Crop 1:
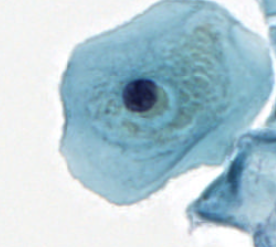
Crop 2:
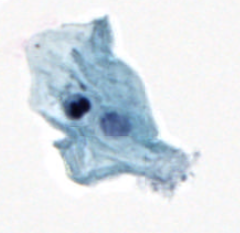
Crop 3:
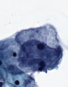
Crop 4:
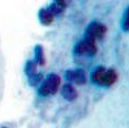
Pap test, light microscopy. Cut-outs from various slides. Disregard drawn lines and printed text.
Crop 1: intermediate squamous cell(s)
Crop 2: intermediate squamous cell(s)
Crop 3: Gardnerella vaginalis (shift in flora suggestive of bacterial vaginosis)
Crop 4: neutrophil(s)